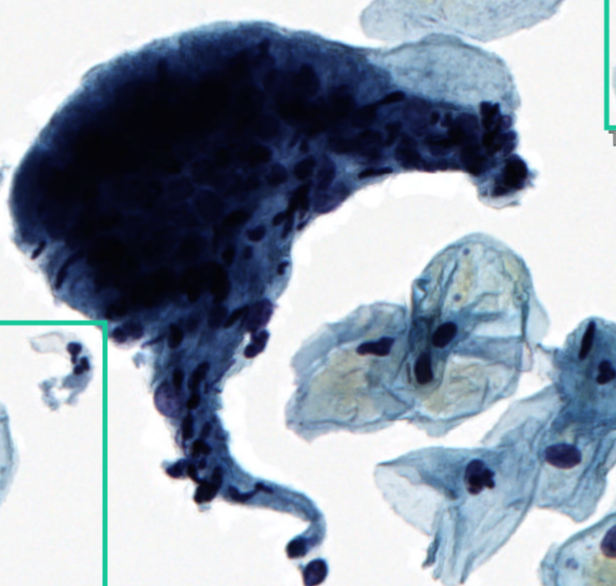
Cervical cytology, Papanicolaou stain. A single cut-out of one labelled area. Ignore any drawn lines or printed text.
Finding: endocervical glandular cell(s)
Category: normal cellular component